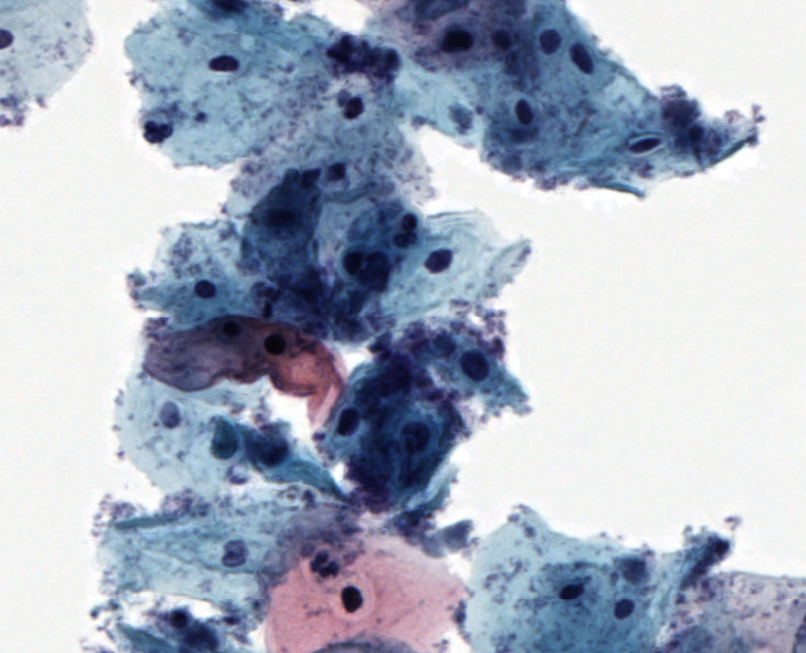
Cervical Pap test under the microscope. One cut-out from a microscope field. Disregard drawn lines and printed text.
Read as shift in flora suggestive of bacterial vaginosis.